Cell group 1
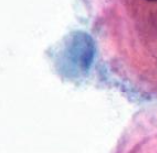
Papanicolaou-stained cervical cytology.
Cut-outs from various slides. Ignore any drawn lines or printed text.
Read as Trichomonas vaginalis.
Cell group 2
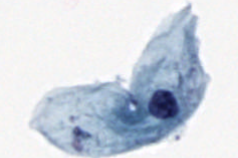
Intermediate squamous cell(s).